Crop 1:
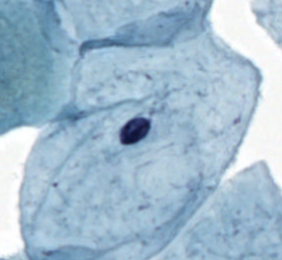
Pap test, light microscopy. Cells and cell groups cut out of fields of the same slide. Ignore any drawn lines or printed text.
{"finding": "intermediate squamous cell(s)", "category": "normal cellular component"}
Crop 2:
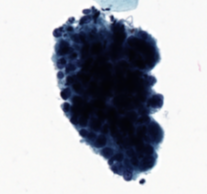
{"finding": "atypical glandular cells, favor neoplastic", "category": "epithelial cell abnormality, glandular"}
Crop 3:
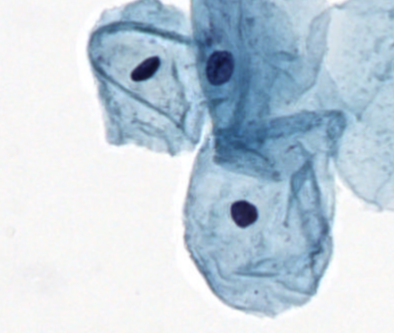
{"finding": "intermediate squamous cell(s)", "category": "normal cellular component"}